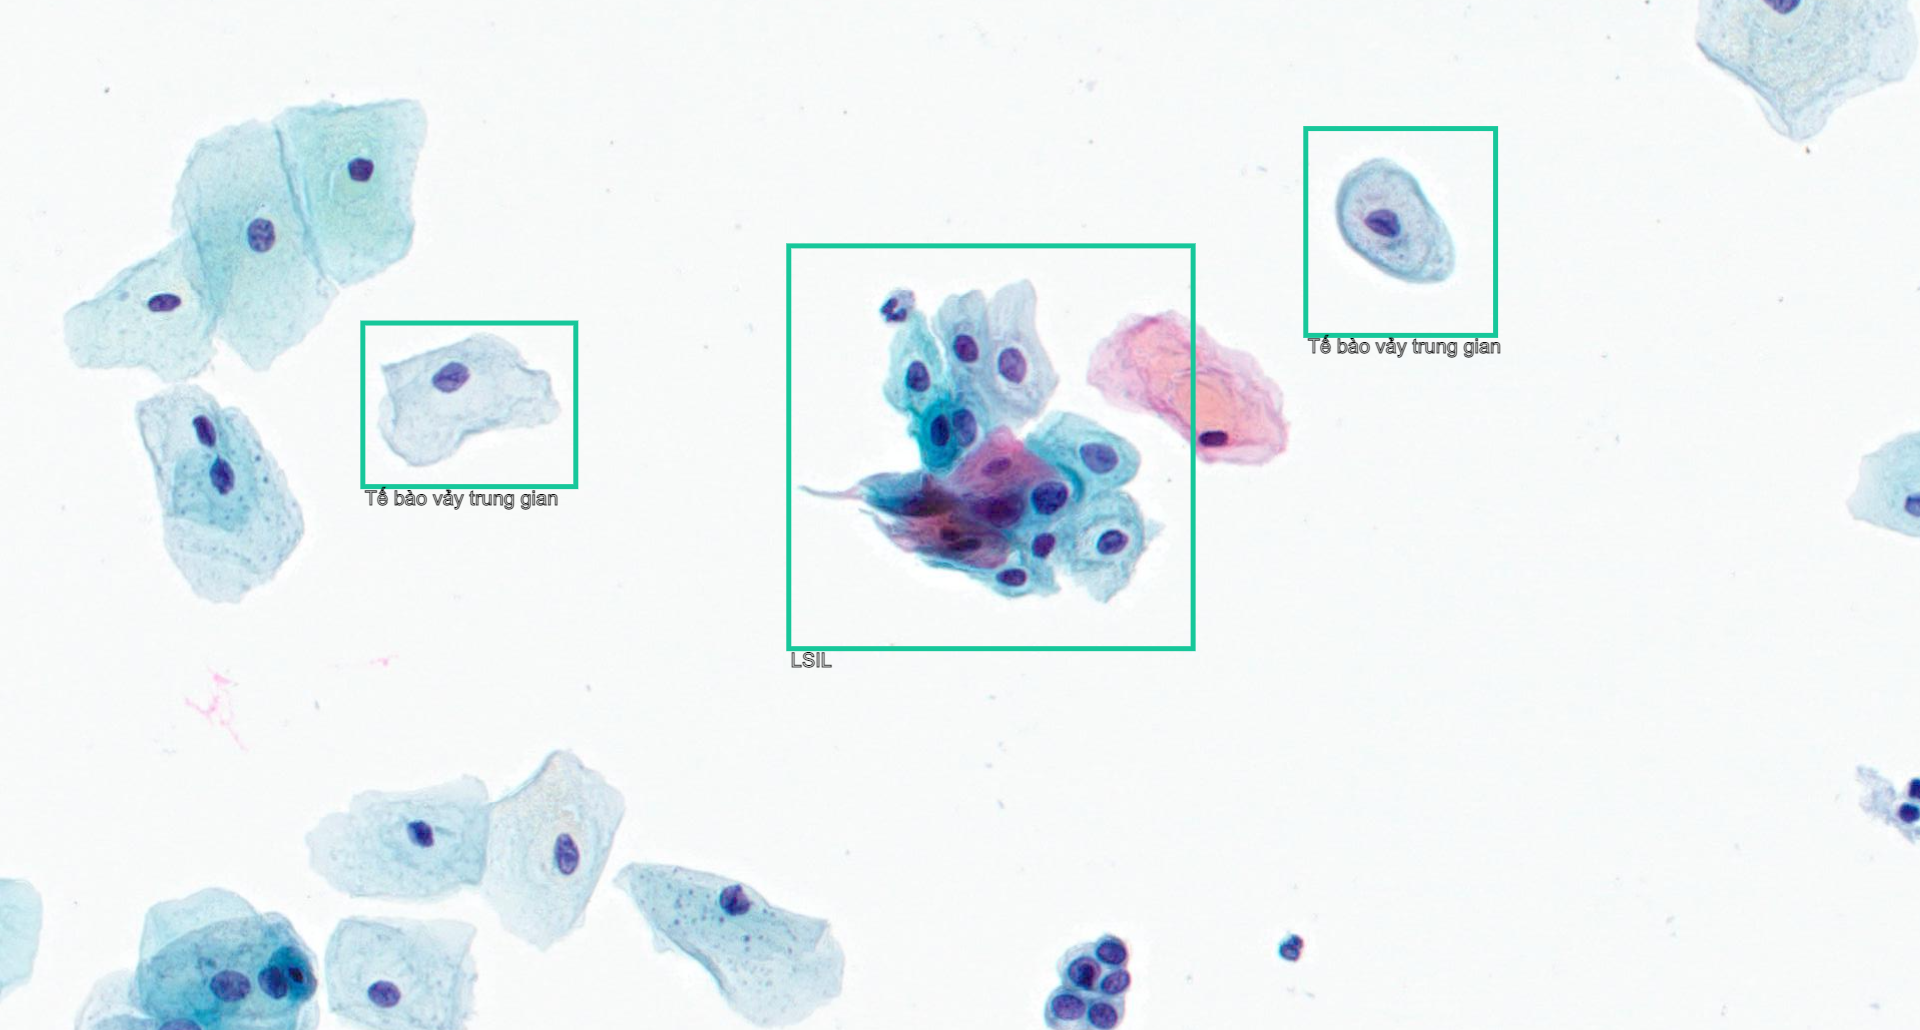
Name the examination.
Cervical Pap test under the microscope.
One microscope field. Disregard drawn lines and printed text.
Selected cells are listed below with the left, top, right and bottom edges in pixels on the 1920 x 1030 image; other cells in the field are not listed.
1. Intermediate squamous cell(s): left=253, top=85, right=462, bottom=301
2. Intermediate squamous cell(s): left=273, top=751, right=523, bottom=930
3. Intermediate squamous cell(s): left=363, top=323, right=576, bottom=487
4. Low-grade squamous intraepithelial lesion (LSIL): left=789, top=246, right=1193, bottom=649
5. Superficial squamous cell(s): left=1077, top=289, right=1329, bottom=493
6. Intermediate squamous cell(s): left=1306, top=129, right=1496, bottom=335